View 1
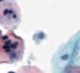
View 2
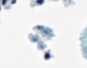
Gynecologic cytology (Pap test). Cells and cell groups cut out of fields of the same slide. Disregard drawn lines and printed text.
View 1: Trichomonas vaginalis
View 2: Trichomonas vaginalis